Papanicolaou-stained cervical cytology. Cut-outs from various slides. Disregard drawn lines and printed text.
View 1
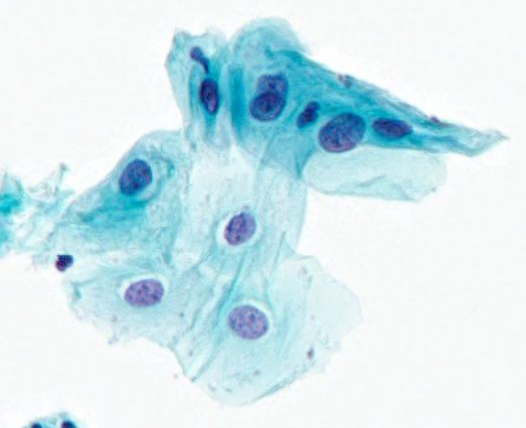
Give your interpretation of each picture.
Seen here: squamous cell(s) with repair (category: non-neoplastic finding).
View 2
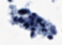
This shows polymorphonuclear neutrophil(s).
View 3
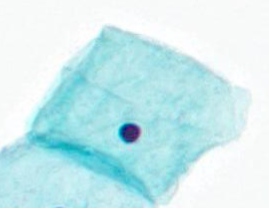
Read as superficial squamous cell(s).
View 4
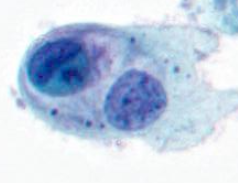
Low-grade squamous intraepithelial lesion (LSIL). Category: epithelial cell abnormality, squamous.
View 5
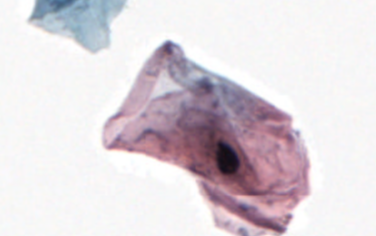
This shows superficial squamous cell(s).